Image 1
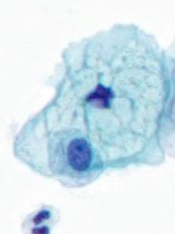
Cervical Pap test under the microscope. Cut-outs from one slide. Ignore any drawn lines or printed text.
This shows intermediate squamous cell(s).
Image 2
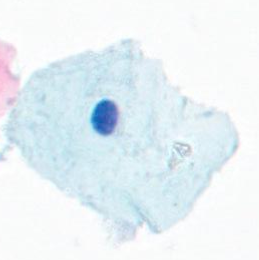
The finding here is intermediate squamous cell(s).
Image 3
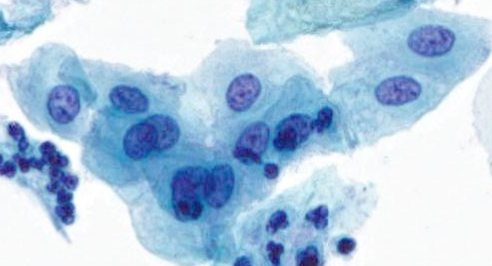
Interpretation: squamous metaplasia.
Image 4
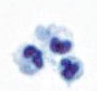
Interpretation: neutrophil(s).
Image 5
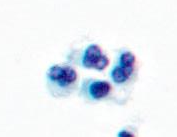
The finding here is neutrophil(s).